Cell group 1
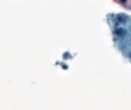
Papanicolaou-stained cervical cytology.
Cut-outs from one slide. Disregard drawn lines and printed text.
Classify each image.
Interpretation: Trichomonas vaginalis.
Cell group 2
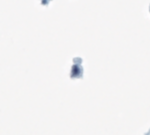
Read as Trichomonas vaginalis.